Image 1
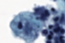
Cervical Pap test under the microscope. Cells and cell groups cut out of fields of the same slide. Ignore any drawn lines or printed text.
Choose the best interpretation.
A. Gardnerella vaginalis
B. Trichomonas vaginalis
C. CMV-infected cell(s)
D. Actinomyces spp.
A. Gardnerella vaginalis
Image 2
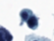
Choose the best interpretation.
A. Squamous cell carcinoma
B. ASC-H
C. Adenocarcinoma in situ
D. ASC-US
B. ASC-H
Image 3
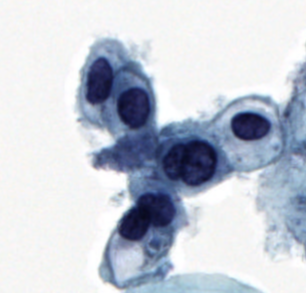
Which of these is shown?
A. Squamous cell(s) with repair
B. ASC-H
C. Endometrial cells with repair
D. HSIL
B. ASC-H